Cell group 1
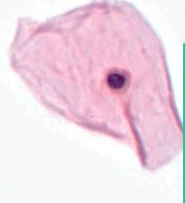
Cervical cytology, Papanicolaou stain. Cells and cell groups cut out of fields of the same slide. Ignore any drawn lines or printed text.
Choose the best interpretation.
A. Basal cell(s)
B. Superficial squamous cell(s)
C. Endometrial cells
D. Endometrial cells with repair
B. Superficial squamous cell(s)
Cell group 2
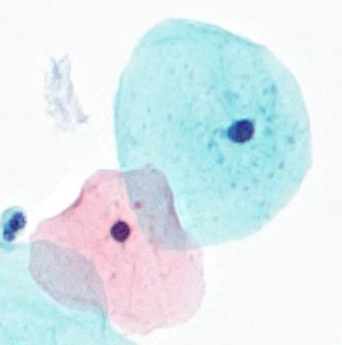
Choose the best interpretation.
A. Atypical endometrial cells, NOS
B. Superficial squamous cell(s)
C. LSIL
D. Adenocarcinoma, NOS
B. Superficial squamous cell(s)
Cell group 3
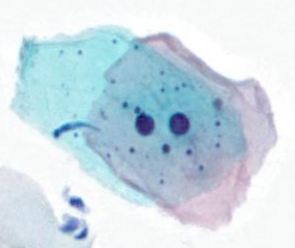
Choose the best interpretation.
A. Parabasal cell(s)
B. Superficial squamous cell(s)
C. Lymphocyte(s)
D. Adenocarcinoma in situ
B. Superficial squamous cell(s)